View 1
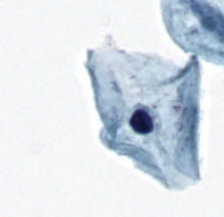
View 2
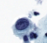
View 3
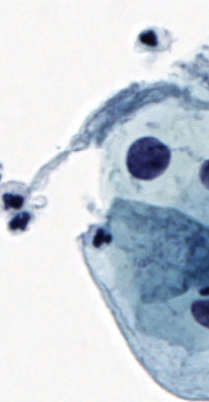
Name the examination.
Pap test, light microscopy.
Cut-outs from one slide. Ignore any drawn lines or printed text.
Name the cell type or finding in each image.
View 1: intermediate squamous cell(s)
View 2: high-grade squamous intraepithelial lesion (HSIL)
View 3: intermediate squamous cell(s)